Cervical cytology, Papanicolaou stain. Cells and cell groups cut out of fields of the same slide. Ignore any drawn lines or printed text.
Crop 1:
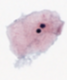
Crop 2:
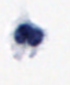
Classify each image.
Crop 1: superficial squamous cell(s)
Crop 2: polymorphonuclear neutrophil(s)